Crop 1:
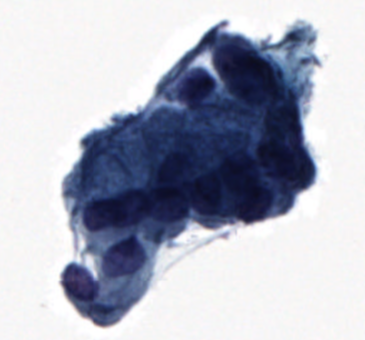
Cervical cytology, Papanicolaou stain.
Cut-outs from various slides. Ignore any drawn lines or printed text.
Seen here: endocervical glandular cell(s) (category: normal cellular component).
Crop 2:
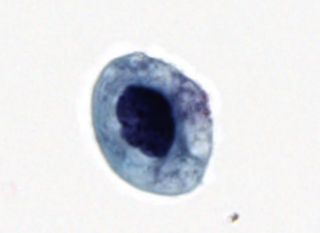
Read as HSIL.
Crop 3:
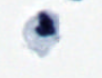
The finding here is polymorphonuclear neutrophil(s).
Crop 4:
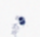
Interpretation: polymorphonuclear neutrophil(s).
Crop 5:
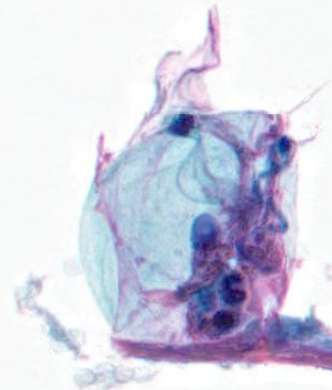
Intermediate squamous cell(s).
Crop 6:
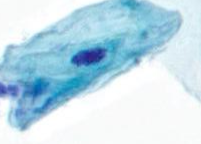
The finding here is superficial squamous cell(s).
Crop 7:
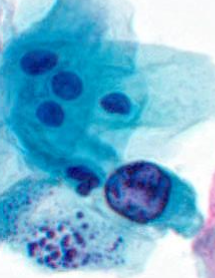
The finding here is HSIL.
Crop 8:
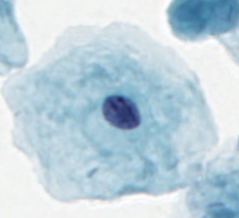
Seen here: intermediate squamous cell(s) (category: normal cellular component).